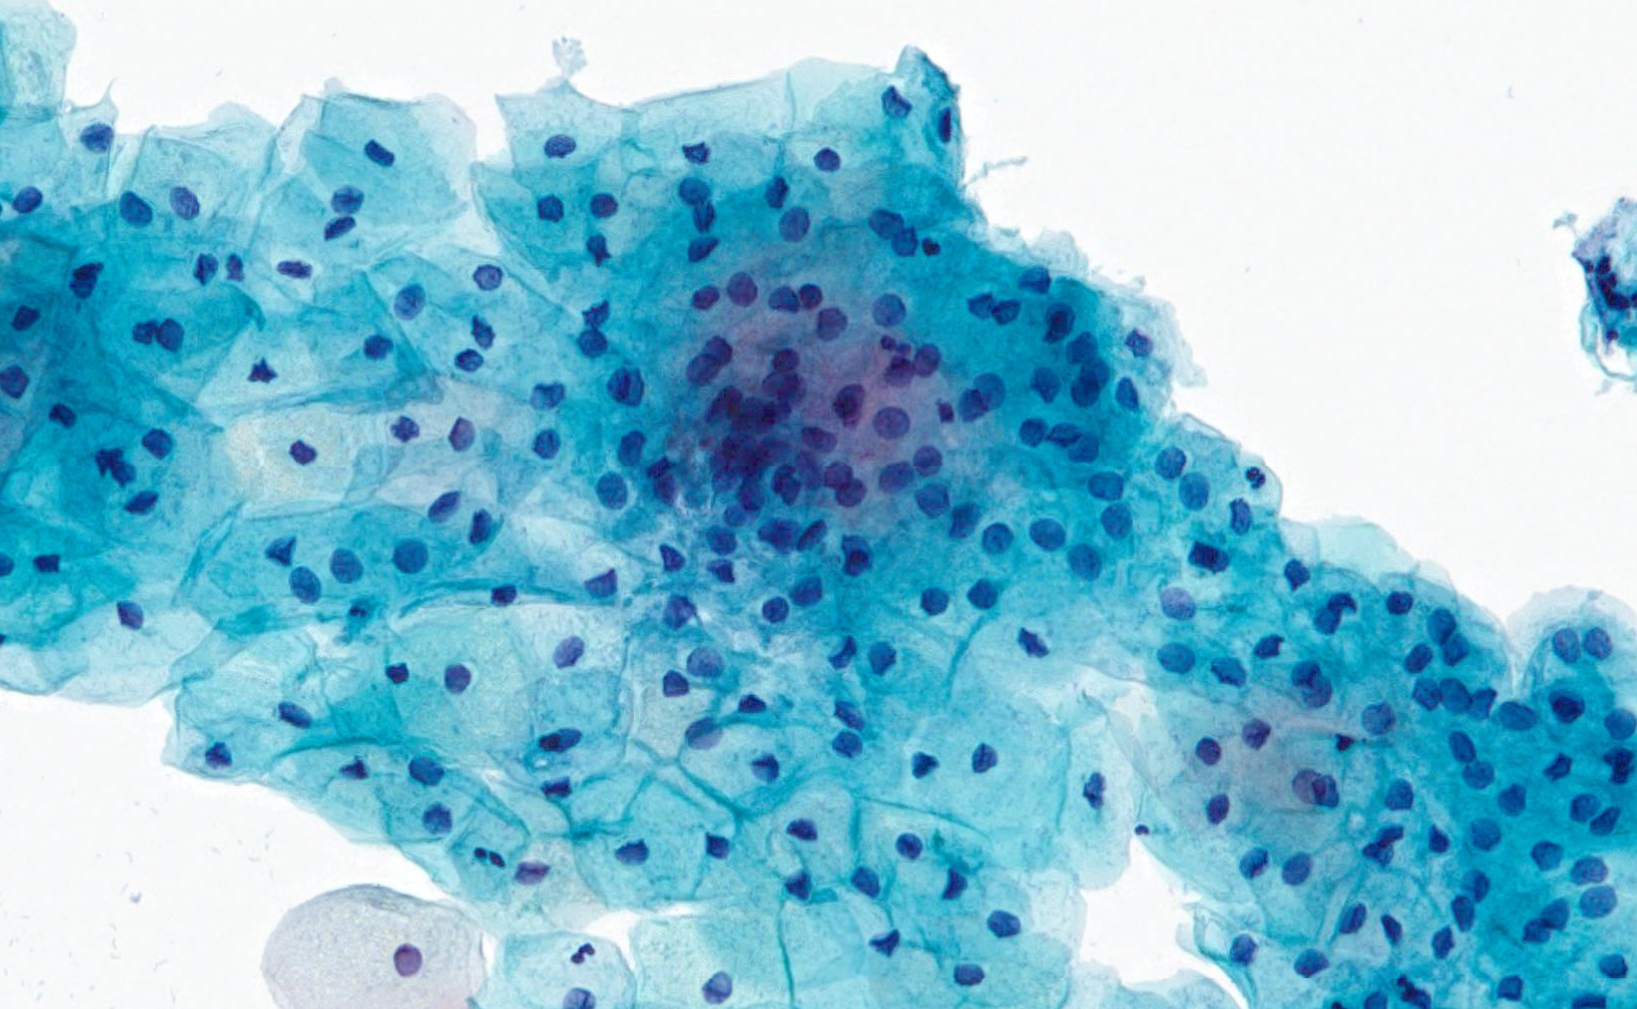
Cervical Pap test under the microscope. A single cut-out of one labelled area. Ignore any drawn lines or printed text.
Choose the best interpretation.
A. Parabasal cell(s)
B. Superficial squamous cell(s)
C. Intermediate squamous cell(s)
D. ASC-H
C. Intermediate squamous cell(s)